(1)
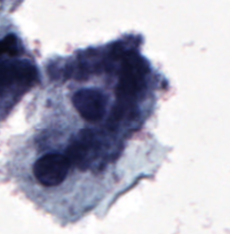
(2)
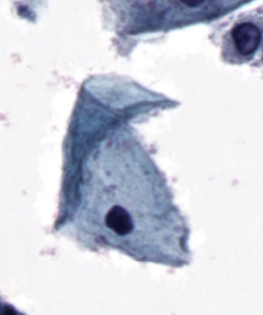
Cervical cytology, Papanicolaou stain.
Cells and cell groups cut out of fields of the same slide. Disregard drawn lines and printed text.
{"image_1": "Gardnerella vaginalis", "image_2": "superficial squamous cell(s)"}